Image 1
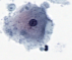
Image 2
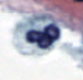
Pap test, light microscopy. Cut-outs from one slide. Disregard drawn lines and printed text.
Image 1: shift in flora suggestive of bacterial vaginosis
Image 2: neutrophil(s)